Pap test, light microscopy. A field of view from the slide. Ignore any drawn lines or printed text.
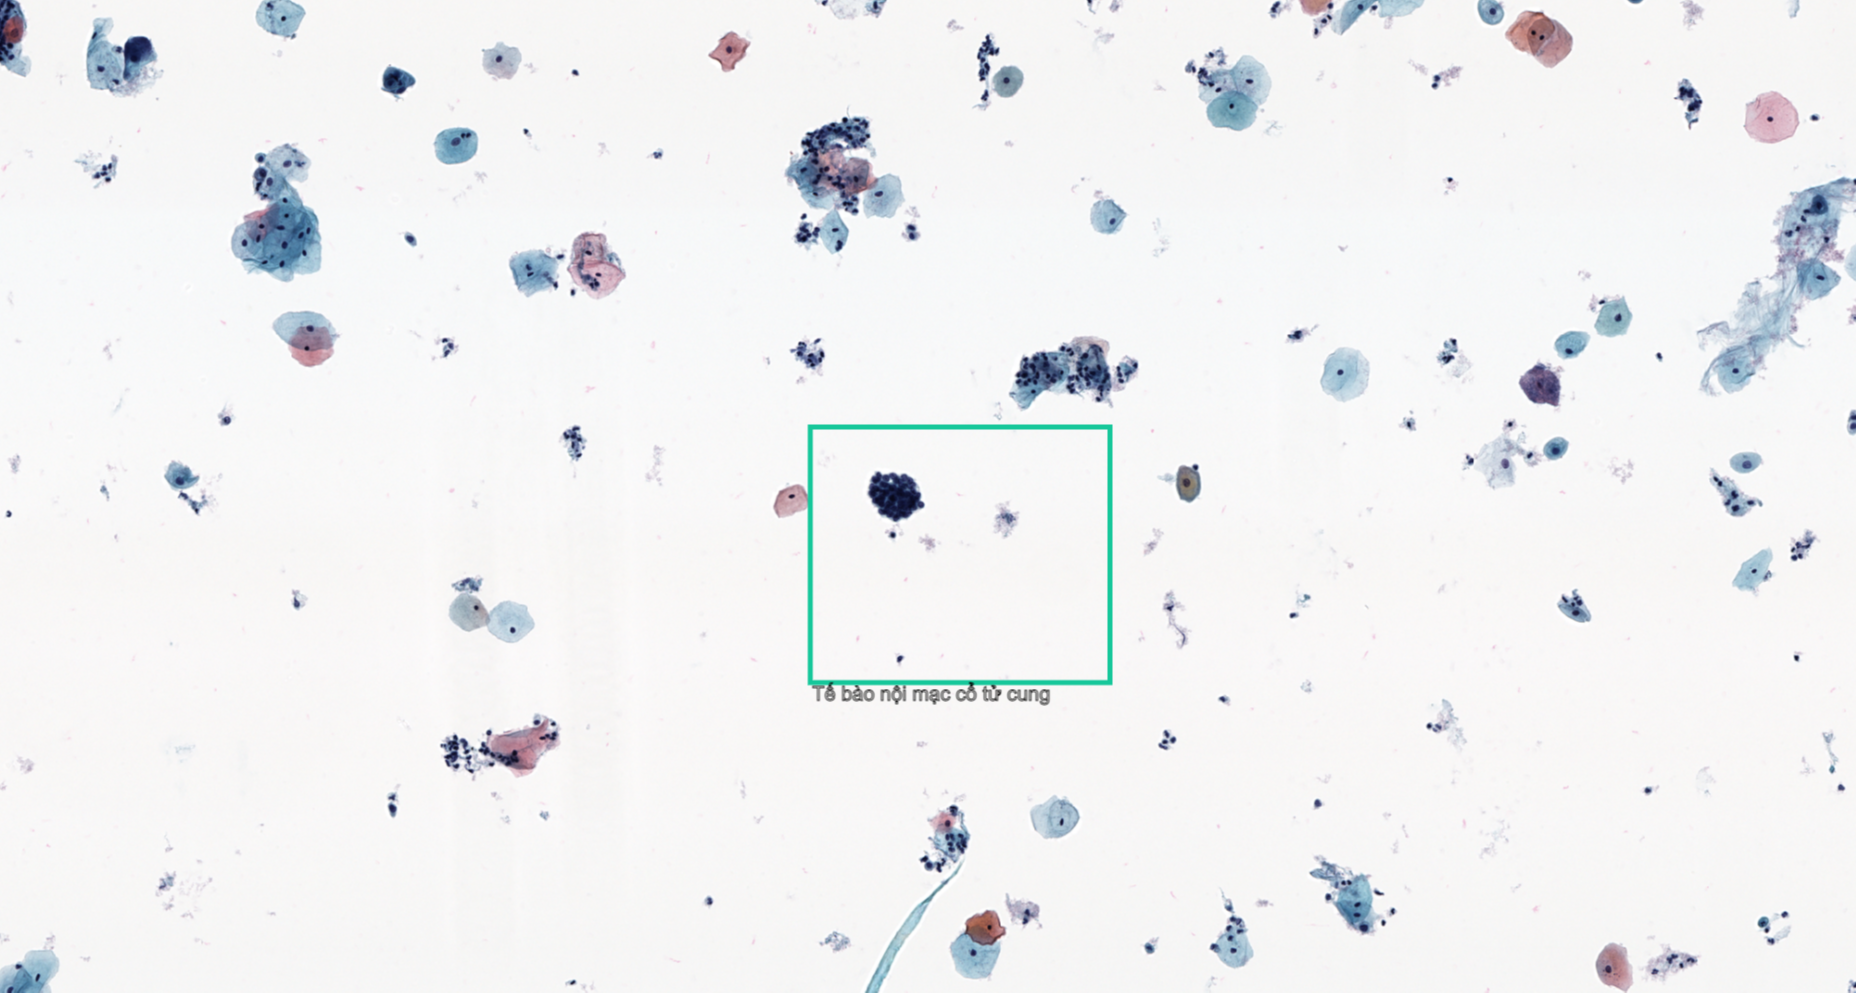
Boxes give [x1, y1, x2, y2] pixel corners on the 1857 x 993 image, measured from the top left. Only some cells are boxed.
1. Intermediate squamous cell(s): [158, 135, 433, 304]
2. Polymorphonuclear neutrophil(s): [390, 694, 531, 793]
3. Superficial squamous cell(s): [507, 192, 732, 342]
4. Endometrial cells: [811, 428, 1110, 683]